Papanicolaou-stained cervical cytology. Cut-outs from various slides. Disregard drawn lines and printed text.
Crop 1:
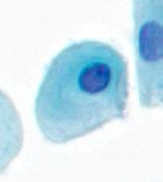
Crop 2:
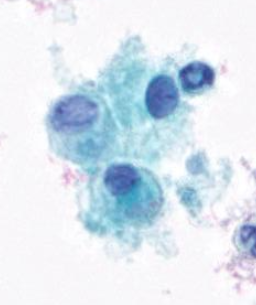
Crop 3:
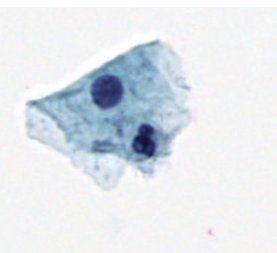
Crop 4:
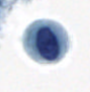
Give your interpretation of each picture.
Crop 1: squamous metaplasia
Crop 2: atypical glandular cells, favor neoplastic
Crop 3: intermediate squamous cell(s)
Crop 4: parabasal cell(s)